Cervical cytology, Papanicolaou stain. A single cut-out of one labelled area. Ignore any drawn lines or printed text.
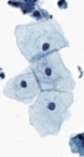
Finding: superficial squamous cell(s)
Category: normal cellular component